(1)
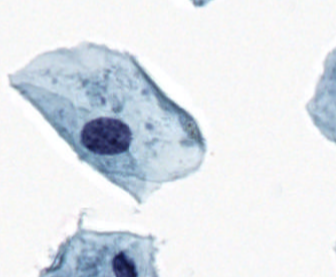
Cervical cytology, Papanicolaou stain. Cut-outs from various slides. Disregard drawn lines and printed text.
Finding: atypical squamous cells of undetermined significance (ASC-US)
Category: epithelial cell abnormality, squamous
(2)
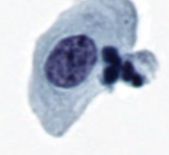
Finding: low-grade squamous intraepithelial lesion (LSIL)
Category: epithelial cell abnormality, squamous
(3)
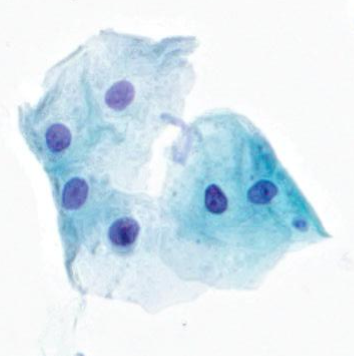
Finding: intermediate squamous cell(s)
Category: normal cellular component
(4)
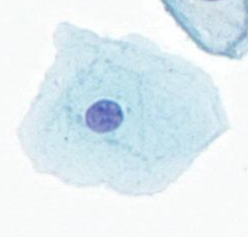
Finding: intermediate squamous cell(s)
Category: normal cellular component
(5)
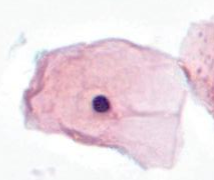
Finding: superficial squamous cell(s)
Category: normal cellular component
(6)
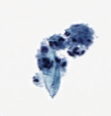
Finding: neutrophil(s)